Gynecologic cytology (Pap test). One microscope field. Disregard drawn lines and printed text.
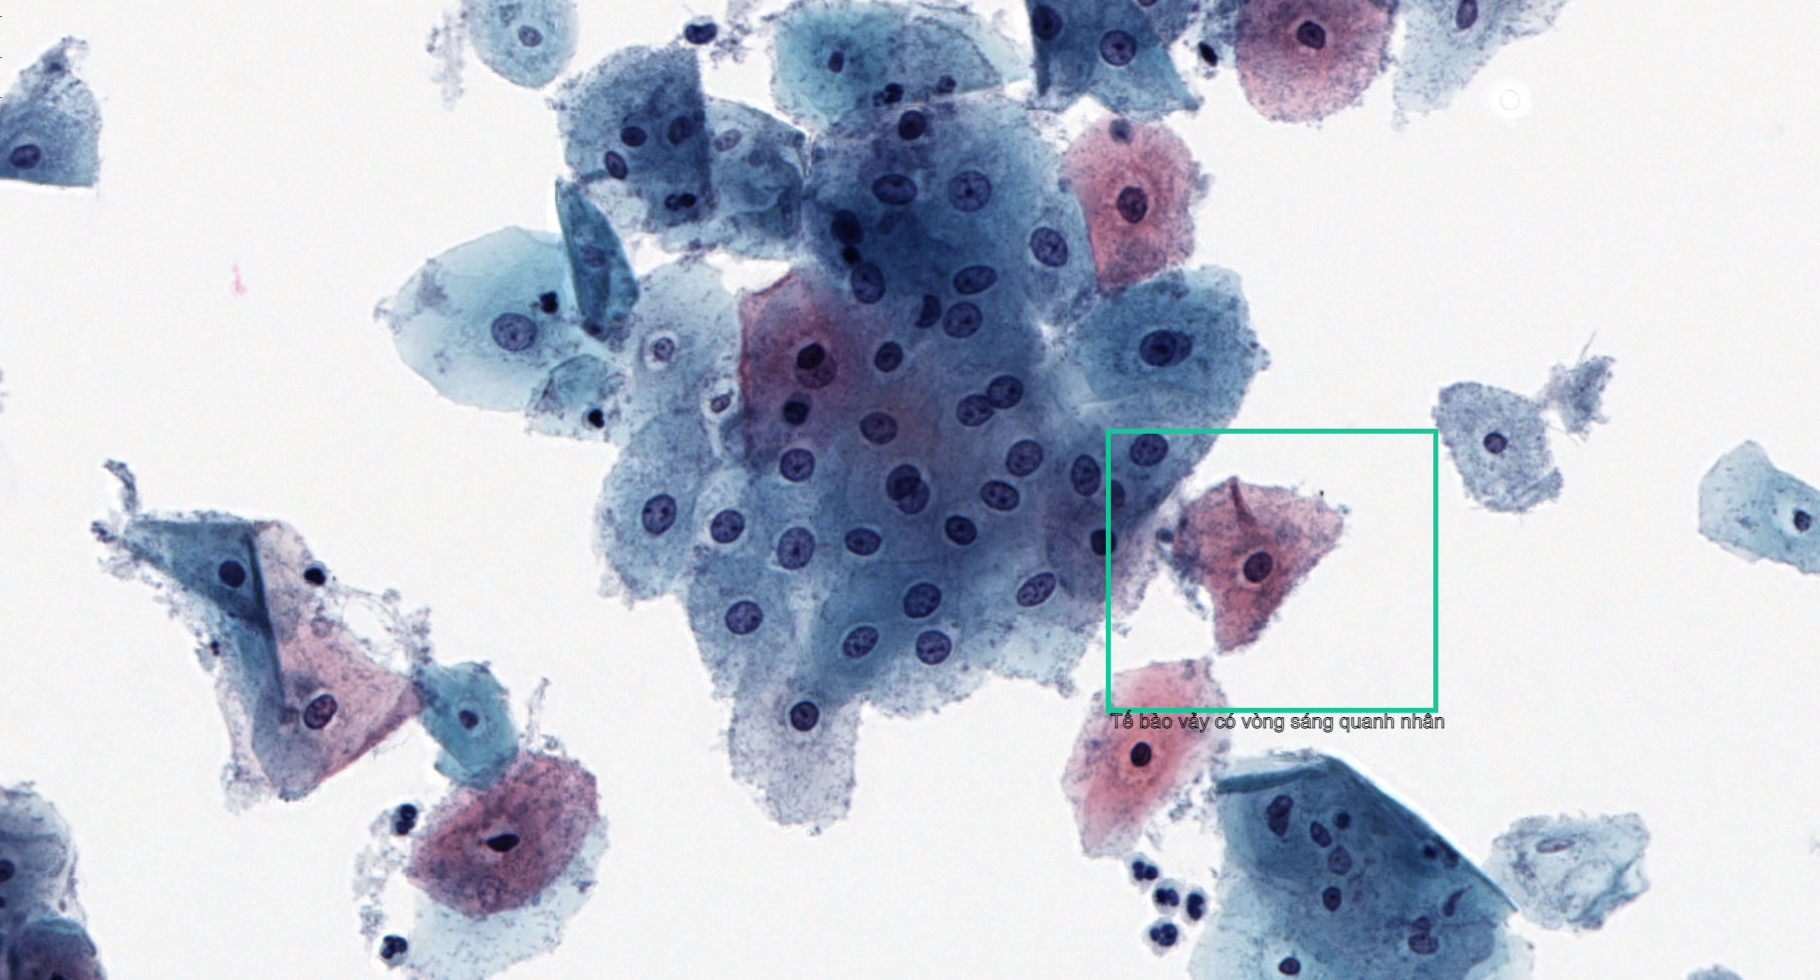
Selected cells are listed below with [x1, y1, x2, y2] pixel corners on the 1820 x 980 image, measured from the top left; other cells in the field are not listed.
1. Squamous cell(s) with a perinuclear halo: [511, 213, 832, 498]
2. Squamous cell(s) with a perinuclear halo: [1108, 431, 1436, 710]